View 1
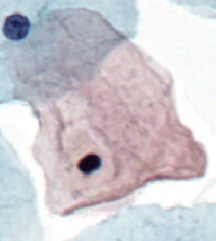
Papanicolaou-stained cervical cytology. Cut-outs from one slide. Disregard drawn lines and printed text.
Finding: superficial squamous cell(s)
Category: normal cellular component
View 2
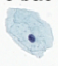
Finding: intermediate squamous cell(s)
Category: normal cellular component
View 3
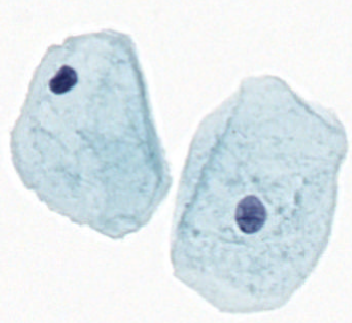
Finding: intermediate squamous cell(s)
Category: normal cellular component
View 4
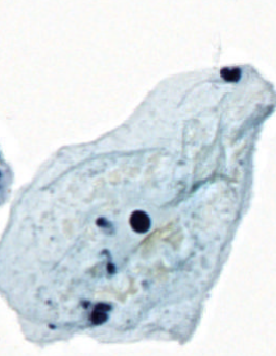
Finding: superficial squamous cell(s)
Category: normal cellular component
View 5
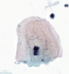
Finding: superficial squamous cell(s)
Category: normal cellular component
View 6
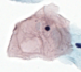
Finding: superficial squamous cell(s)
Category: normal cellular component